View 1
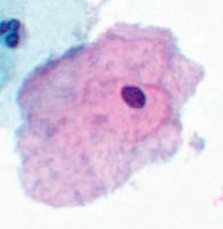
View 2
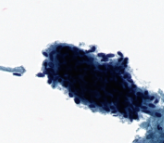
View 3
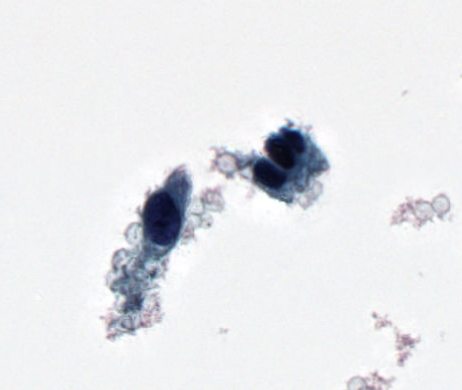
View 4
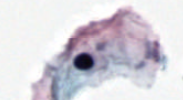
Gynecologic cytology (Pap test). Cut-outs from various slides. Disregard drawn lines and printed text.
View 1: Gardnerella vaginalis
View 2: parabasal cell(s)
View 3: atypical glandular cells, not otherwise specified (AGC-NOS)
View 4: superficial squamous cell(s)